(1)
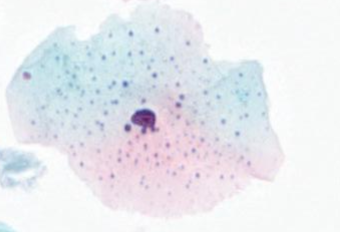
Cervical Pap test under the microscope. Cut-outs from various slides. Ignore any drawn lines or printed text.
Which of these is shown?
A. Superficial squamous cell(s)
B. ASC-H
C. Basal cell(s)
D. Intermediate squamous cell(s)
A. Superficial squamous cell(s)
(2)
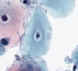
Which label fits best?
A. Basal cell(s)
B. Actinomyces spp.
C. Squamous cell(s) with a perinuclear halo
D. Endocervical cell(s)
C. Squamous cell(s) with a perinuclear halo